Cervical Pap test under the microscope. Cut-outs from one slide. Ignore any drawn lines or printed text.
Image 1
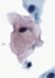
Superficial squamous cell(s).
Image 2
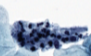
Neutrophil(s).
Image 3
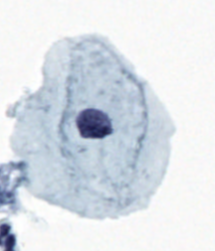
Intermediate squamous cell(s).
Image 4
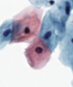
The finding here is superficial squamous cell(s).